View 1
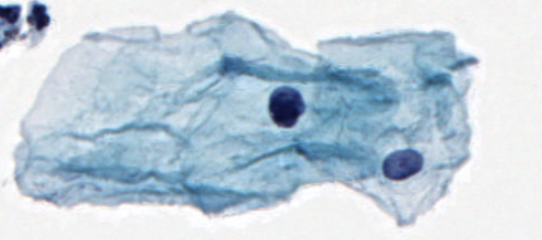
Pap test, light microscopy.
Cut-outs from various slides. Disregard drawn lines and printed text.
This shows intermediate squamous cell(s).
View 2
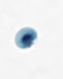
Parabasal cell(s).
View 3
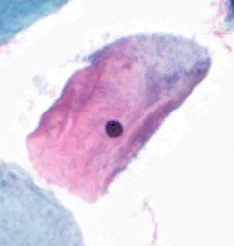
The finding here is superficial squamous cell(s).